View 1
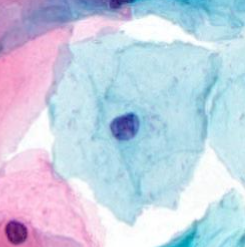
Pap test, light microscopy.
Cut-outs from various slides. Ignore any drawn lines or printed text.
This shows intermediate squamous cell(s).
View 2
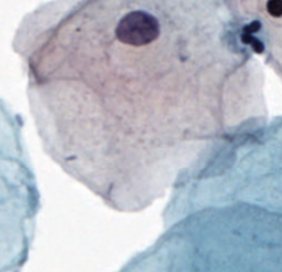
Interpretation: intermediate squamous cell(s).
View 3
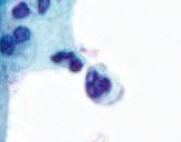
Read as polymorphonuclear neutrophil(s).
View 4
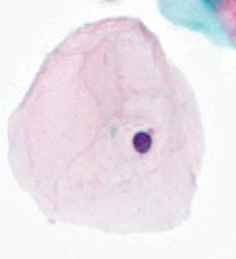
Superficial squamous cell(s).